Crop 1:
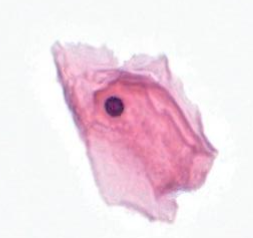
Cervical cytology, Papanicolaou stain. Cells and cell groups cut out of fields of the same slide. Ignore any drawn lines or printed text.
Superficial squamous cell(s).
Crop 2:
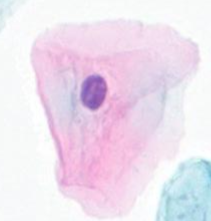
Read as superficial squamous cell(s).
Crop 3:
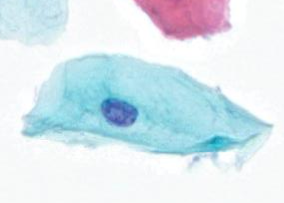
Intermediate squamous cell(s).
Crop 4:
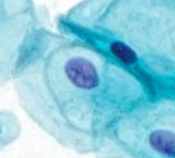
Read as atypical squamous cells of undetermined significance (ASC-US).
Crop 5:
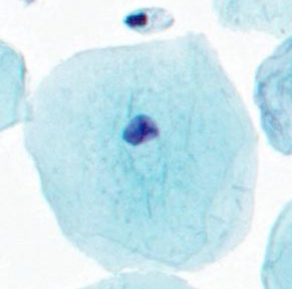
Read as intermediate squamous cell(s).
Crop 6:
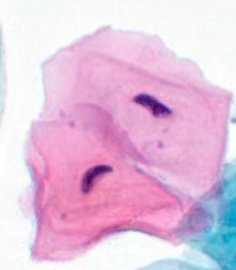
Superficial squamous cell(s). Category: normal cellular component.
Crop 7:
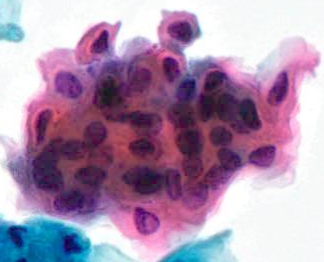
Read as atypical squamous cells of undetermined significance (ASC-US).
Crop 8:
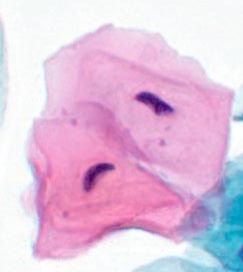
Seen here: superficial squamous cell(s) (category: normal cellular component).